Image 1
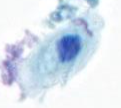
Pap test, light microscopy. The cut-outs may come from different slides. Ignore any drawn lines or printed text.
Finding: intermediate squamous cell(s)
Category: normal cellular component
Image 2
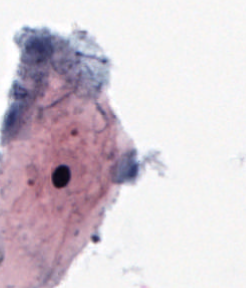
Finding: superficial squamous cell(s)
Category: normal cellular component
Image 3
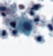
Finding: parabasal cell(s)
Category: normal cellular component
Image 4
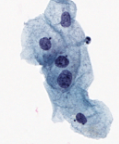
Finding: LSIL
Category: epithelial cell abnormality, squamous
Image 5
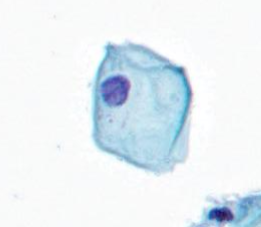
Finding: intermediate squamous cell(s)
Category: normal cellular component